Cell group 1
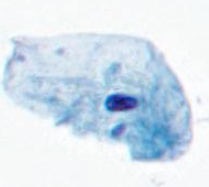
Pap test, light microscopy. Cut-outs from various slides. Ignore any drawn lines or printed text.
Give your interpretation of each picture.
Superficial squamous cell(s). Category: normal cellular component.
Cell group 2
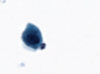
This shows ASC-H.
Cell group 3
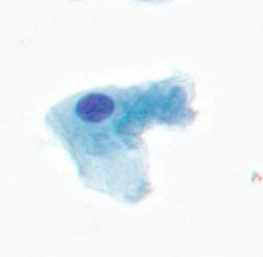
Interpretation: ASC-US.
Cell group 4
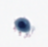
Basal cell(s). Category: normal cellular component.
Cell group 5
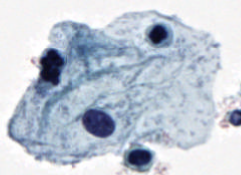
The finding here is intermediate squamous cell(s).
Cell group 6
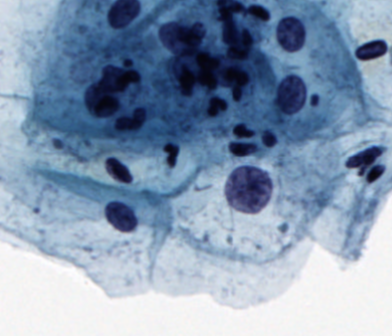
Interpretation: intermediate squamous cell(s).
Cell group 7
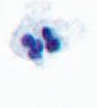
This shows polymorphonuclear neutrophil(s).
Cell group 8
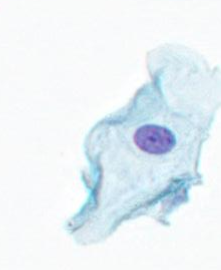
Seen here: intermediate squamous cell(s) (category: normal cellular component).